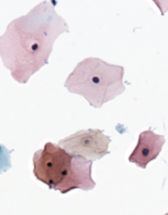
Pap test, light microscopy.
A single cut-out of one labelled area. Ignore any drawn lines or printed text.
Finding: superficial squamous cell(s)
Category: normal cellular component